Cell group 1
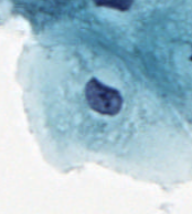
Papanicolaou-stained cervical cytology.
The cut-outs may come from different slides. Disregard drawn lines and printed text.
{"finding": "intermediate squamous cell(s)", "category": "normal cellular component"}
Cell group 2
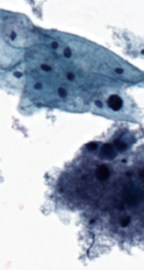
{"finding": "ASC-US", "category": "epithelial cell abnormality, squamous"}
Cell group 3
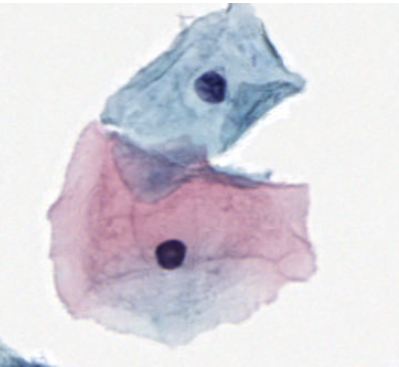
{"finding": "superficial squamous cell(s)", "category": "normal cellular component"}
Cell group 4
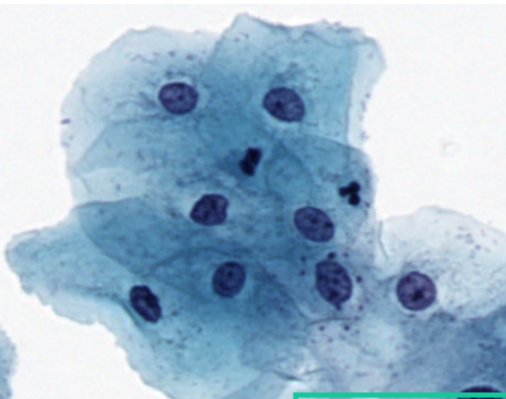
{"finding": "intermediate squamous cell(s)", "category": "normal cellular component"}
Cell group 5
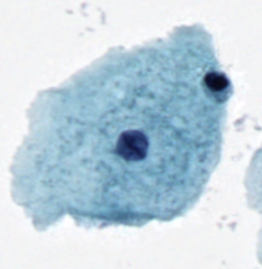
{"finding": "intermediate squamous cell(s)", "category": "normal cellular component"}
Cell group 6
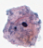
{"finding": "superficial squamous cell(s)", "category": "normal cellular component"}